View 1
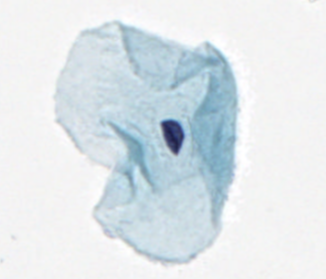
Cervical Pap test under the microscope.
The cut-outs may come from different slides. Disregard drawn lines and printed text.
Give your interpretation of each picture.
Superficial squamous cell(s).
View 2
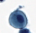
Read as parabasal cell(s).
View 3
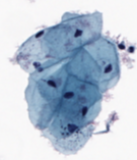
Intermediate squamous cell(s).
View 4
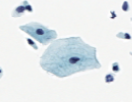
Intermediate squamous cell(s). Category: normal cellular component.